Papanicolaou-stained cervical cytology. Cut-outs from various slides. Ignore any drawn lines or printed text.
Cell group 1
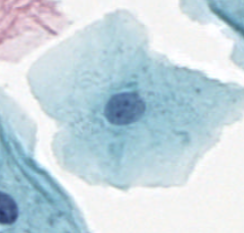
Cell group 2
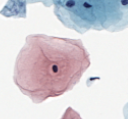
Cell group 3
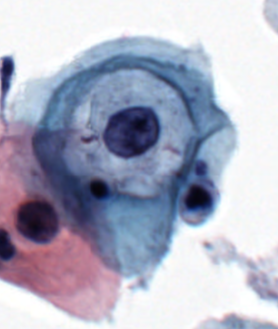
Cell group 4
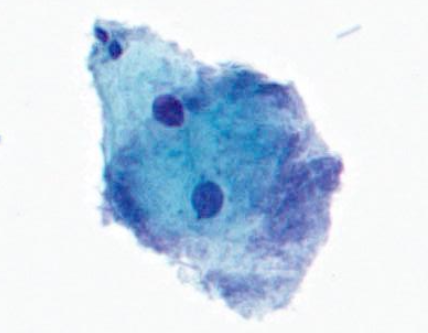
Cell group 1: intermediate squamous cell(s)
Cell group 2: superficial squamous cell(s)
Cell group 3: low-grade squamous intraepithelial lesion (LSIL)
Cell group 4: shift in flora suggestive of bacterial vaginosis